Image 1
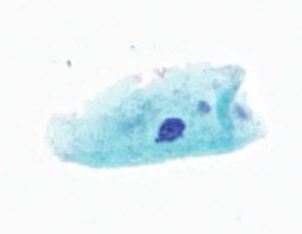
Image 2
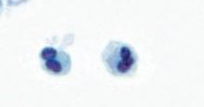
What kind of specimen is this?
Cervical cytology, Papanicolaou stain.
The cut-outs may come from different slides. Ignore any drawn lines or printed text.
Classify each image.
Image 1: Trichomonas vaginalis
Image 2: neutrophil(s)